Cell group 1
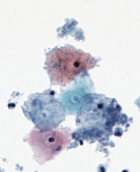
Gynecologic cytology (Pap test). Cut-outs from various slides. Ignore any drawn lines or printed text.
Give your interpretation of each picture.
Shift in flora suggestive of bacterial vaginosis.
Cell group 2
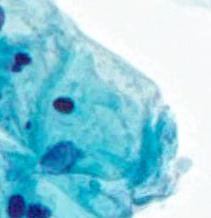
The finding here is superficial squamous cell(s).
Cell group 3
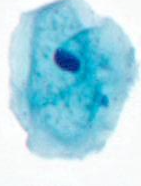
Seen here: superficial squamous cell(s) (category: normal cellular component).
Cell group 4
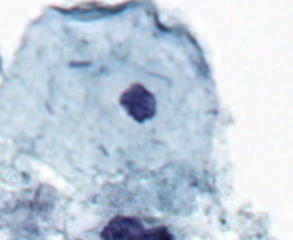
Interpretation: superficial squamous cell(s).